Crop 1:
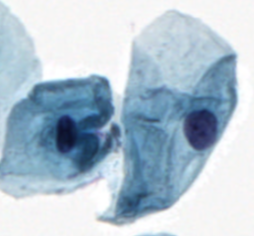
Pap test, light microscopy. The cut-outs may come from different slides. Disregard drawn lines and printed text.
Finding: intermediate squamous cell(s)
Category: normal cellular component
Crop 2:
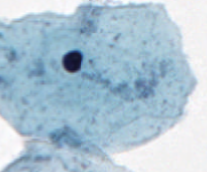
Finding: superficial squamous cell(s)
Category: normal cellular component
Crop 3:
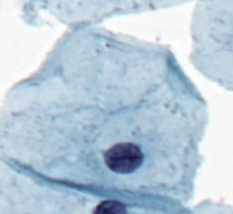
Finding: intermediate squamous cell(s)
Category: normal cellular component
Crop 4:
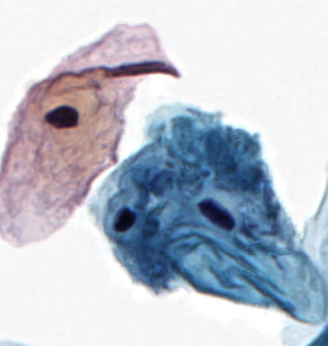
Finding: superficial squamous cell(s)
Category: normal cellular component
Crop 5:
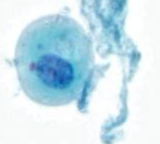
Finding: parabasal cell(s)
Category: normal cellular component